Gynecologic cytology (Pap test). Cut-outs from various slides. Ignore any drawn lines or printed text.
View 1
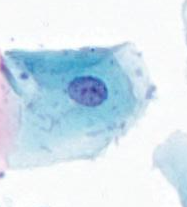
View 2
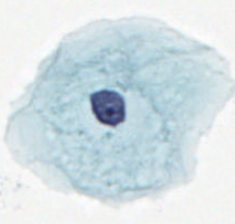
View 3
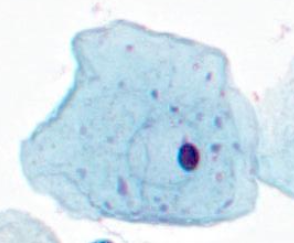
View 1: intermediate squamous cell(s)
View 2: intermediate squamous cell(s)
View 3: superficial squamous cell(s)